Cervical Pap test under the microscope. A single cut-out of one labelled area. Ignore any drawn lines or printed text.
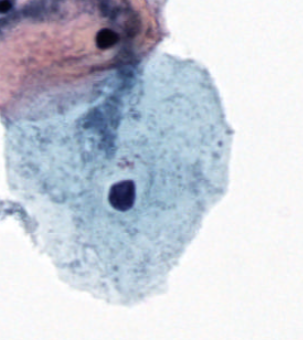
This shows intermediate squamous cell(s).